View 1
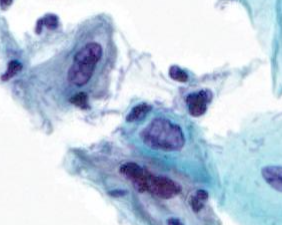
Cervical cytology, Papanicolaou stain.
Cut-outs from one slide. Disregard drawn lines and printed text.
Finding: cell(s) infected with herpes simplex virus (HSV)
Category: organism
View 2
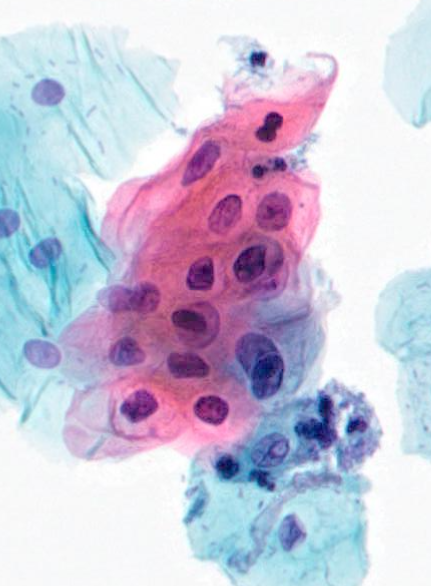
Finding: atypical squamous cells of undetermined significance (ASC-US)
Category: epithelial cell abnormality, squamous
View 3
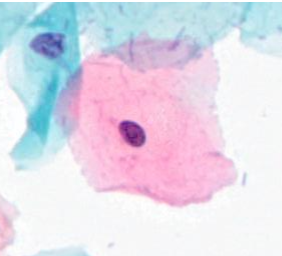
Finding: superficial squamous cell(s)
Category: normal cellular component
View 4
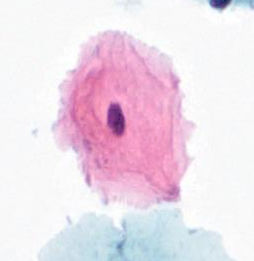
Finding: superficial squamous cell(s)
Category: normal cellular component